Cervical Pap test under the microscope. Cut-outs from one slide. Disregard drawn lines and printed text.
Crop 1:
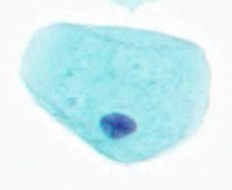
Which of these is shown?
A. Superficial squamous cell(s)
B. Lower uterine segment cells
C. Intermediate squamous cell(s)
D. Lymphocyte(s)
C. Intermediate squamous cell(s)
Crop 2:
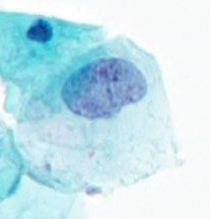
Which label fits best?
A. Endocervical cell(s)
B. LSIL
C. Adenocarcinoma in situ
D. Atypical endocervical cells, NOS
B. LSIL